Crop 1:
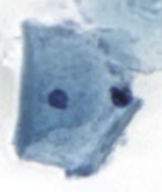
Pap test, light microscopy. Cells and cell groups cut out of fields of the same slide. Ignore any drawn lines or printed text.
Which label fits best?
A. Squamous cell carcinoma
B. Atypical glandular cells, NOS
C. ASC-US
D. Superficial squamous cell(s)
D. Superficial squamous cell(s)
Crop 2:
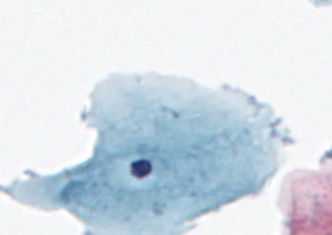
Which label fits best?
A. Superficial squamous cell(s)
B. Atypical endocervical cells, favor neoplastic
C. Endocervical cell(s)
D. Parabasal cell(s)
A. Superficial squamous cell(s)
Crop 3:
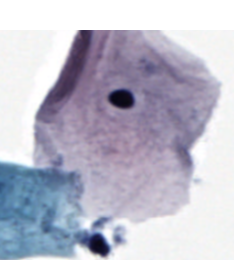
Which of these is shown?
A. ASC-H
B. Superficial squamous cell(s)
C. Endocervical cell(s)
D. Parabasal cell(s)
B. Superficial squamous cell(s)